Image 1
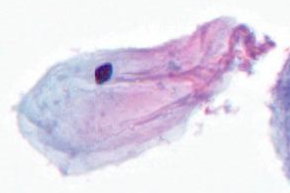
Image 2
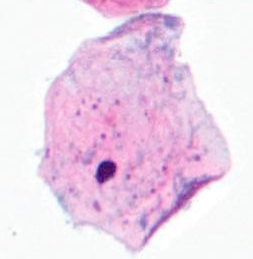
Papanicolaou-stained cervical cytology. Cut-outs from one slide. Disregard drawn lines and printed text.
Image 1: superficial squamous cell(s)
Image 2: superficial squamous cell(s)